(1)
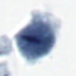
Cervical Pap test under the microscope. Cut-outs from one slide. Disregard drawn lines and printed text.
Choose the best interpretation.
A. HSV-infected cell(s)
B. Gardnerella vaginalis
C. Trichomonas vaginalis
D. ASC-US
C. Trichomonas vaginalis
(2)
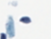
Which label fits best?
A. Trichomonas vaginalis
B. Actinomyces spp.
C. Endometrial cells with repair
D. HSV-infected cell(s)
A. Trichomonas vaginalis